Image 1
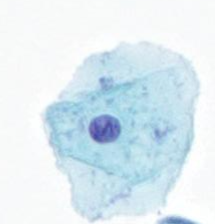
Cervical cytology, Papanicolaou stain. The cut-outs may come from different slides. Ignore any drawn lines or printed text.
Interpretation: intermediate squamous cell(s).
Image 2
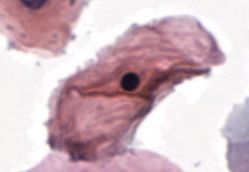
The finding here is superficial squamous cell(s).
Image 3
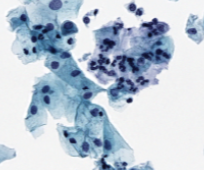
The finding here is neutrophil(s).
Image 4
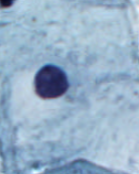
Intermediate squamous cell(s). Category: normal cellular component.
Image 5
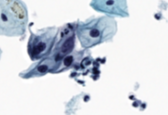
Seen here: LSIL (category: epithelial cell abnormality, squamous).
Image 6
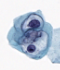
LSIL.
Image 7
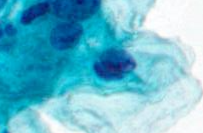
Seen here: LSIL (category: epithelial cell abnormality, squamous).
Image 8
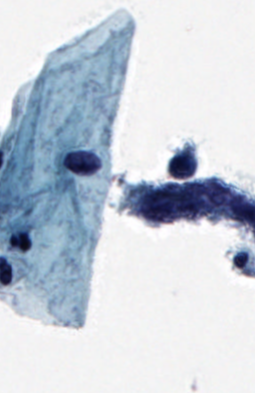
Intermediate squamous cell(s).